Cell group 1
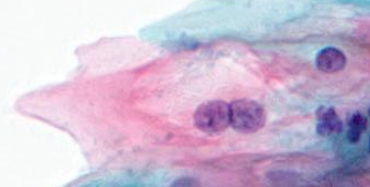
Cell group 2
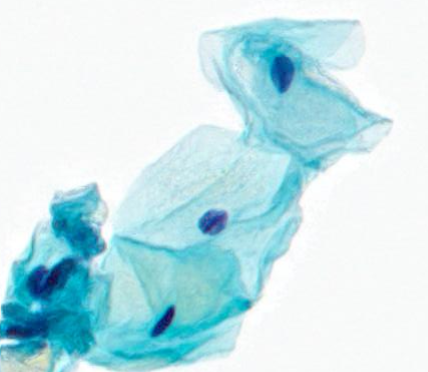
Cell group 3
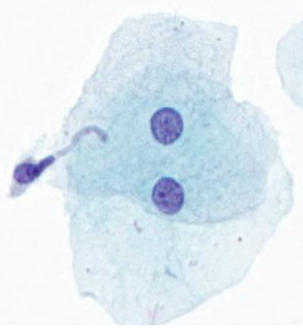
Pap test, light microscopy.
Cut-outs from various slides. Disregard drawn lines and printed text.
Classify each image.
Cell group 1: low-grade squamous intraepithelial lesion (LSIL)
Cell group 2: intermediate squamous cell(s)
Cell group 3: intermediate squamous cell(s)